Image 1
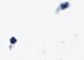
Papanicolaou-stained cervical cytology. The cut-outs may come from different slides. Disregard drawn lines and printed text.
Read as neutrophil(s).
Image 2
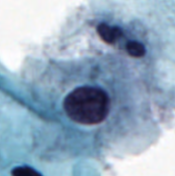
This shows ASC-US.
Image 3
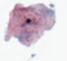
This shows superficial squamous cell(s).
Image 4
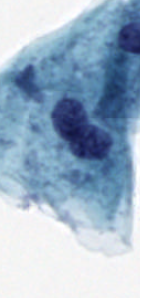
Interpretation: intermediate squamous cell(s).
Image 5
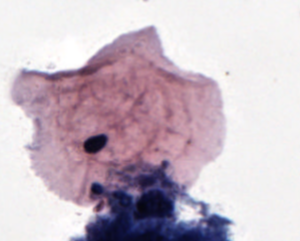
Superficial squamous cell(s). Category: normal cellular component.